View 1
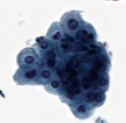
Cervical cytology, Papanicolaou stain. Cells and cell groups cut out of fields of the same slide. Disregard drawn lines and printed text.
This shows parabasal cell(s).
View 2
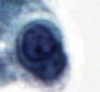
Atypical squamous cells of undetermined significance (ASC-US).
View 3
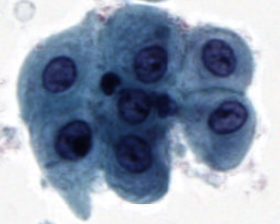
The finding here is squamous metaplasia.